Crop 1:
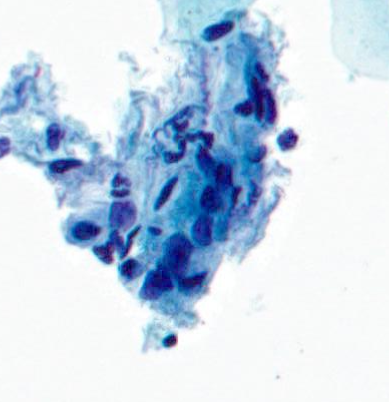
Pap test, light microscopy.
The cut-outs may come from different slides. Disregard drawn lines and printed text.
Interpretation: LSIL.
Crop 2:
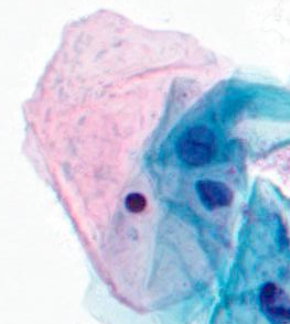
Superficial squamous cell(s).
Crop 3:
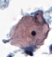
Seen here: superficial squamous cell(s) (category: normal cellular component).
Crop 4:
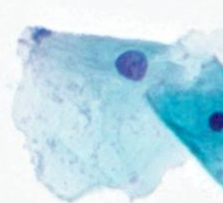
Read as intermediate squamous cell(s).
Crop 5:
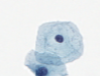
Seen here: intermediate squamous cell(s) (category: normal cellular component).
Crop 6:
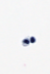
The finding here is neutrophil(s).
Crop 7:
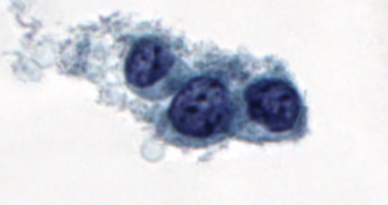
The finding here is endocervical cell(s).
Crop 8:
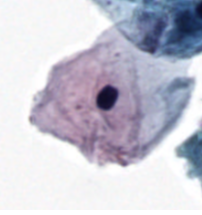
Read as superficial squamous cell(s).